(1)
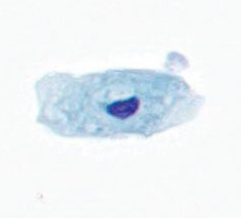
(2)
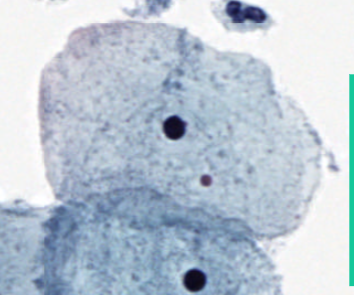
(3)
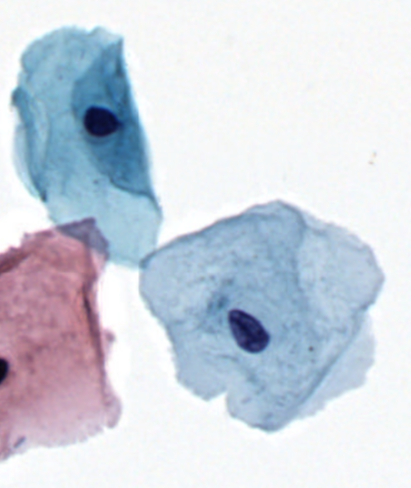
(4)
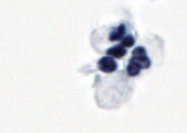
Gynecologic cytology (Pap test).
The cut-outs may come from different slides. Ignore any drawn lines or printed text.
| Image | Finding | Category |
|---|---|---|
| 1 | superficial squamous cell(s) | normal cellular component |
| 2 | superficial squamous cell(s) | normal cellular component |
| 3 | intermediate squamous cell(s) | normal cellular component |
| 4 | polymorphonuclear neutrophil(s) | - |